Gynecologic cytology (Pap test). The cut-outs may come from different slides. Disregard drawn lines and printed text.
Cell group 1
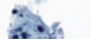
This shows superficial squamous cell(s).
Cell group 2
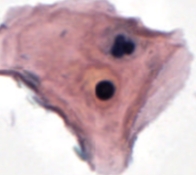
Superficial squamous cell(s).
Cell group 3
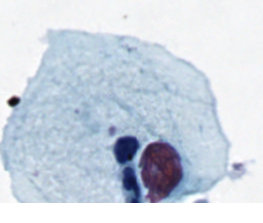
Interpretation: superficial squamous cell(s).
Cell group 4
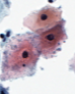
Seen here: Gardnerella vaginalis (category: organism).
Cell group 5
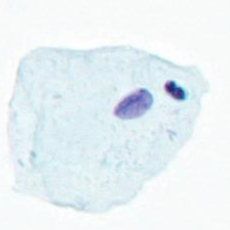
Seen here: intermediate squamous cell(s) (category: normal cellular component).
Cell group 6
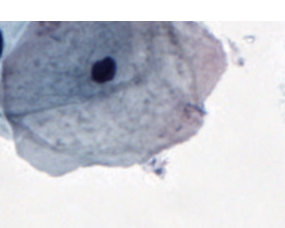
Interpretation: superficial squamous cell(s).